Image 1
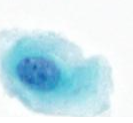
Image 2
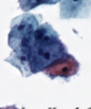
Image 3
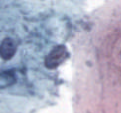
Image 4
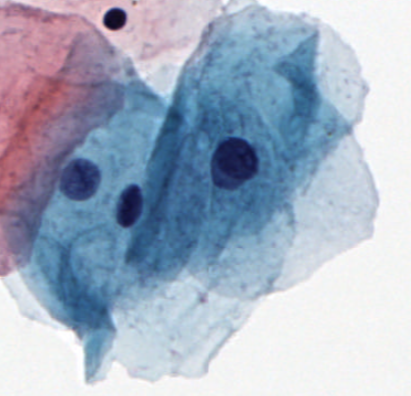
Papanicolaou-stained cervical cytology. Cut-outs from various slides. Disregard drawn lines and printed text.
Image 1: intermediate squamous cell(s)
Image 2: Gardnerella vaginalis
Image 3: Trichomonas vaginalis
Image 4: intermediate squamous cell(s)